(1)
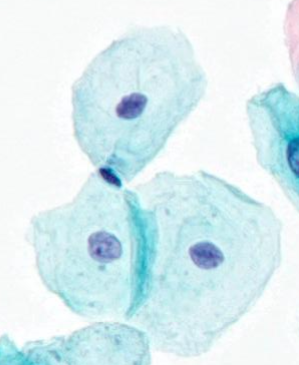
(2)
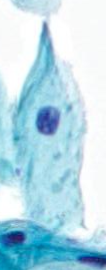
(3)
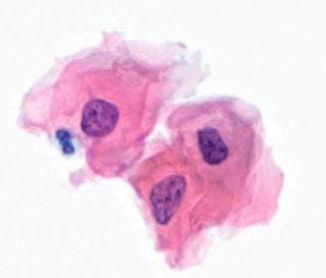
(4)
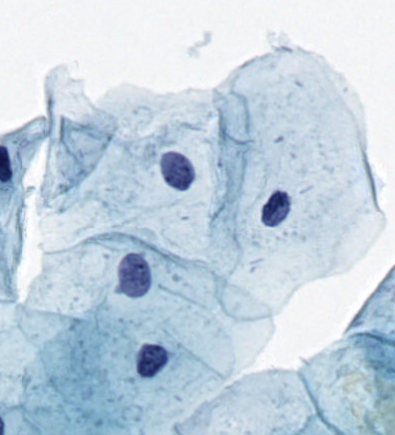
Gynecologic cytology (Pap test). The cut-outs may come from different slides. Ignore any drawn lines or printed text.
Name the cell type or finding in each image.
Image 1: intermediate squamous cell(s)
Image 2: intermediate squamous cell(s)
Image 3: low-grade squamous intraepithelial lesion (LSIL)
Image 4: intermediate squamous cell(s)